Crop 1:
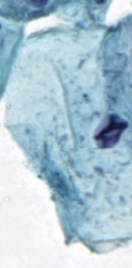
Pap test, light microscopy.
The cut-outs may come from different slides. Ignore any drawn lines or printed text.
Intermediate squamous cell(s). Category: normal cellular component.
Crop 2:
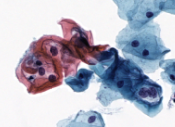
Seen here: low-grade squamous intraepithelial lesion (LSIL) (category: epithelial cell abnormality, squamous).
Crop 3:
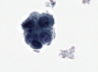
Read as HSIL.
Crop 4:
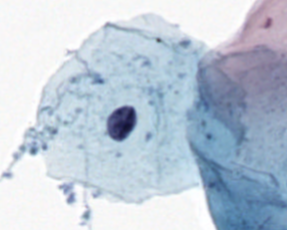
Interpretation: intermediate squamous cell(s).